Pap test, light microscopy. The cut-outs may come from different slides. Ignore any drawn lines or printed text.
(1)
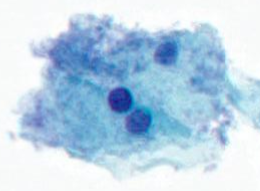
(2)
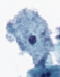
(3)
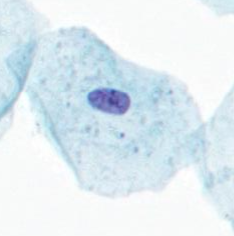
Image 1: shift in flora suggestive of bacterial vaginosis
Image 2: shift in flora suggestive of bacterial vaginosis
Image 3: intermediate squamous cell(s)